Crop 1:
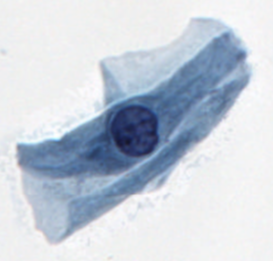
Cervical Pap test under the microscope.
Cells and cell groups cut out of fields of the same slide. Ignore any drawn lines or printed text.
Finding: intermediate squamous cell(s)
Category: normal cellular component
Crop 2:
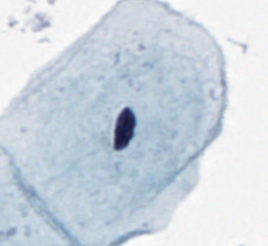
Finding: superficial squamous cell(s)
Category: normal cellular component
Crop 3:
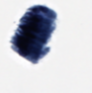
Finding: endocervical glandular cell(s)
Category: normal cellular component
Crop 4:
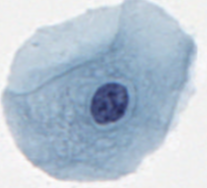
Finding: intermediate squamous cell(s)
Category: normal cellular component
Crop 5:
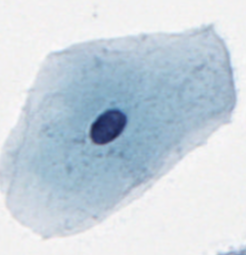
Finding: intermediate squamous cell(s)
Category: normal cellular component
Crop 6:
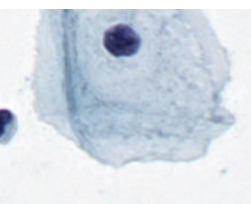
Finding: intermediate squamous cell(s)
Category: normal cellular component